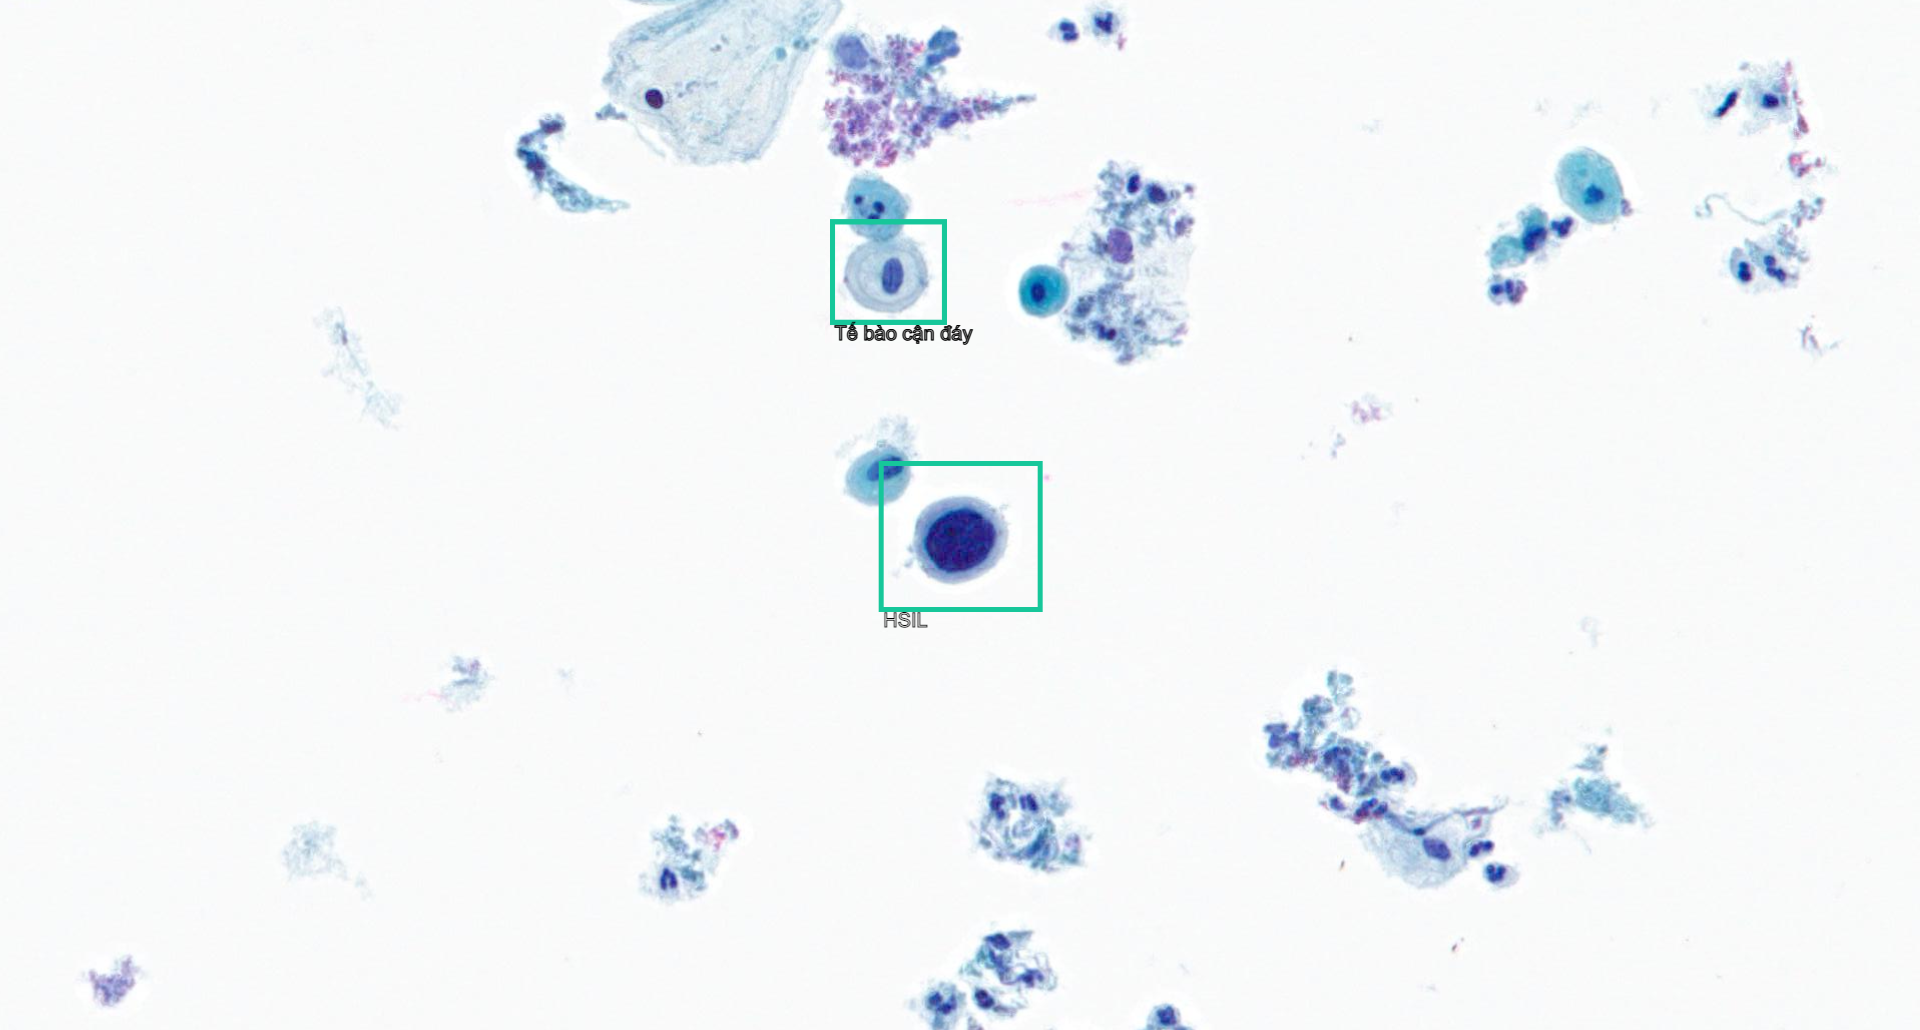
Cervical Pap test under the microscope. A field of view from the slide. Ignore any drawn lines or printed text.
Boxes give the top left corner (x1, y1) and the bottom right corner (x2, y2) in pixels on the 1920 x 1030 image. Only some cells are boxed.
- x1=833, y1=222, x2=944, y2=322: parabasal cell(s)
- x1=881, y1=463, x2=1040, y2=609: HSIL
- x1=1042, y1=0, x2=1138, y2=79: neutrophil(s)